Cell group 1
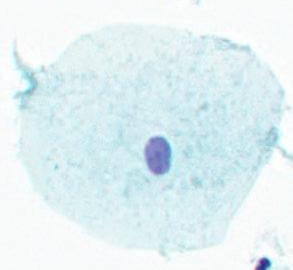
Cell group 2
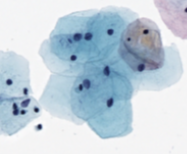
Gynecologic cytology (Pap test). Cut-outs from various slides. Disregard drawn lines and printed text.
{"cell_group_1": "intermediate squamous cell(s)", "cell_group_2": "intermediate squamous cell(s)"}